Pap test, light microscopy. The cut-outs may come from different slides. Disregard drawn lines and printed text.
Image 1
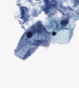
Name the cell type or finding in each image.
The finding here is shift in flora suggestive of bacterial vaginosis.
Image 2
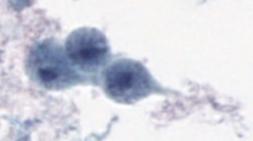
Read as Trichomonas vaginalis.
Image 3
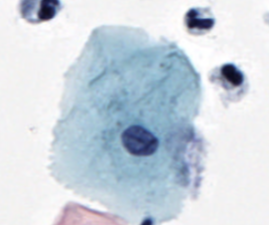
Read as intermediate squamous cell(s).
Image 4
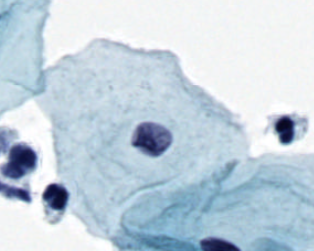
Seen here: intermediate squamous cell(s) (category: normal cellular component).
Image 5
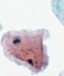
Seen here: superficial squamous cell(s) (category: normal cellular component).
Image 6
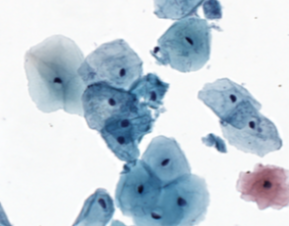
Intermediate squamous cell(s).
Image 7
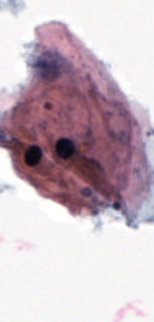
The finding here is superficial squamous cell(s).
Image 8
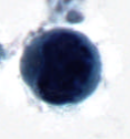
Seen here: ASC-H (category: epithelial cell abnormality, squamous).